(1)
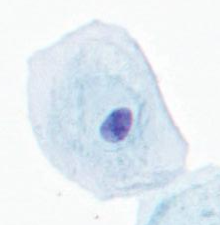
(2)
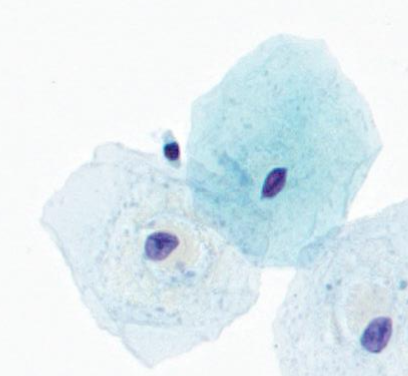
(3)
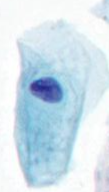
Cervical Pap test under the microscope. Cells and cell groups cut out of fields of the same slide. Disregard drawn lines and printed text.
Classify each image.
Image 1: intermediate squamous cell(s)
Image 2: intermediate squamous cell(s)
Image 3: intermediate squamous cell(s)